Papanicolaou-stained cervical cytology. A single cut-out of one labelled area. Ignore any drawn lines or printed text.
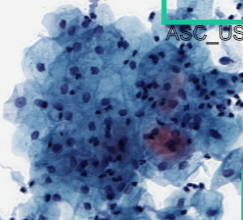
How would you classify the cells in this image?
Seen here: intermediate squamous cell(s) (category: normal cellular component).